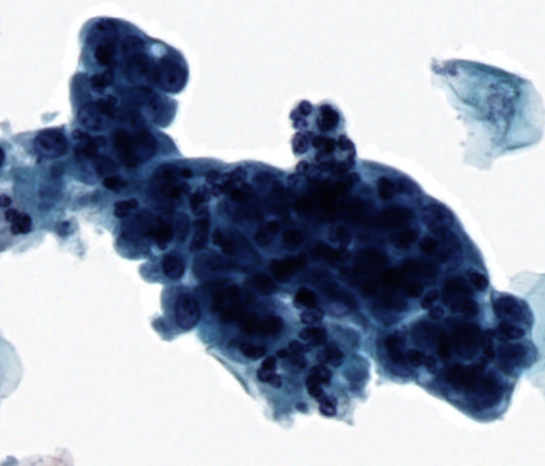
Pap test, light microscopy.
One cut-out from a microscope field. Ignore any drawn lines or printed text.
{"finding": "endocervical cells with repair", "category": "non-neoplastic finding"}